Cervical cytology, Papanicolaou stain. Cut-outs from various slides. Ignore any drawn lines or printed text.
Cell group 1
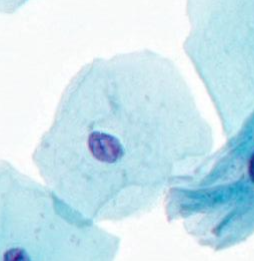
Intermediate squamous cell(s). Category: normal cellular component.
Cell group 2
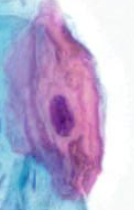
This shows superficial squamous cell(s).
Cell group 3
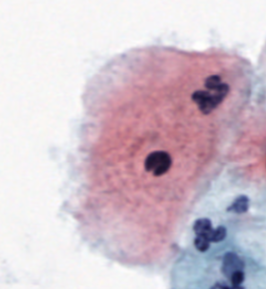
Superficial squamous cell(s).
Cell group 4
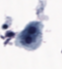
Seen here: parabasal cell(s) (category: normal cellular component).
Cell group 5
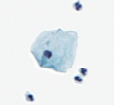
Interpretation: intermediate squamous cell(s).